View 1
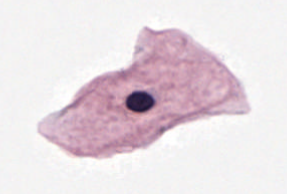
Gynecologic cytology (Pap test).
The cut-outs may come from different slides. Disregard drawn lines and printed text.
Finding: superficial squamous cell(s)
Category: normal cellular component
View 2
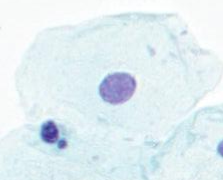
Finding: intermediate squamous cell(s)
Category: normal cellular component
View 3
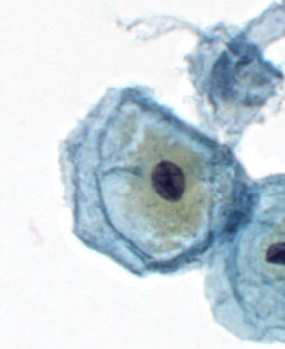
Finding: intermediate squamous cell(s)
Category: normal cellular component
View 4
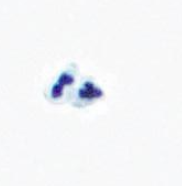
Finding: neutrophil(s)
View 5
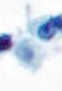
Finding: Trichomonas vaginalis
Category: organism